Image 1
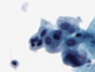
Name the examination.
Gynecologic cytology (Pap test).
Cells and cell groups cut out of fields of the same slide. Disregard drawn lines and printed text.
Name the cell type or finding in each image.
Squamous metaplasia.
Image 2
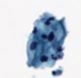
Read as ASC-US.